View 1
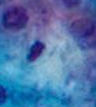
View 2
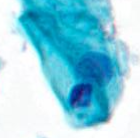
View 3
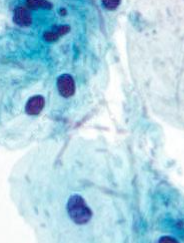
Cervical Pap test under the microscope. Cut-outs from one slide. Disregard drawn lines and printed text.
View 1: superficial squamous cell(s)
View 2: superficial squamous cell(s)
View 3: fungal organisms morphologically consistent with Candida spp.